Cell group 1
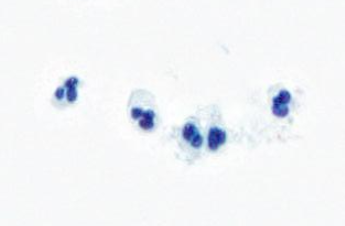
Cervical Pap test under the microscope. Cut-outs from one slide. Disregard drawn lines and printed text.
Neutrophil(s).
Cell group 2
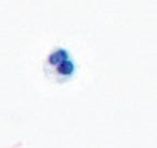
Read as neutrophil(s).
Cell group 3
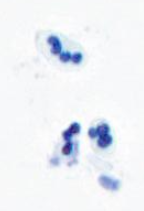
This shows neutrophil(s).
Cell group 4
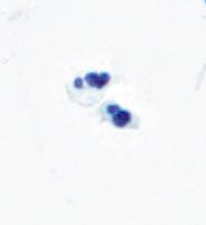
The finding here is neutrophil(s).
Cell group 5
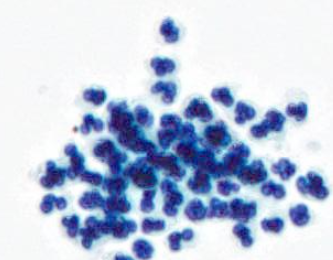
The finding here is neutrophil(s).
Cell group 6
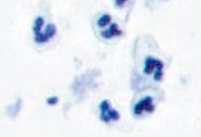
Neutrophil(s).
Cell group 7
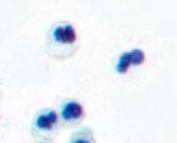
This shows neutrophil(s).
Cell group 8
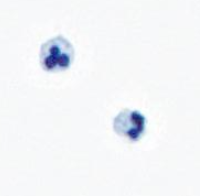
The finding here is neutrophil(s).